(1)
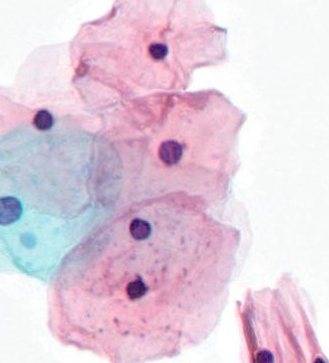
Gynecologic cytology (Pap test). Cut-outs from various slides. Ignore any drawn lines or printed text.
Interpretation: superficial squamous cell(s).
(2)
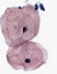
Superficial squamous cell(s).
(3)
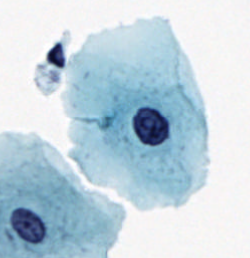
Intermediate squamous cell(s).
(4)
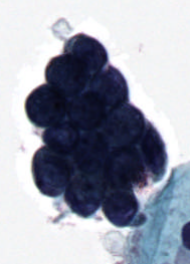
Read as endometrial cells.
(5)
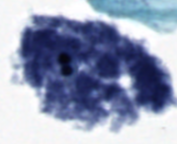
The finding here is Gardnerella vaginalis.